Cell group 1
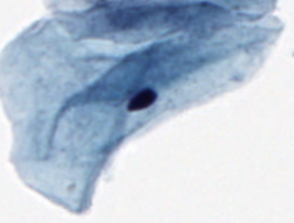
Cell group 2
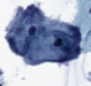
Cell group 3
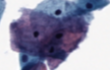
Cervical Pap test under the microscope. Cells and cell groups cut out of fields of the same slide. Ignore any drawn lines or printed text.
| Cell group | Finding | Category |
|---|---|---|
| 1 | superficial squamous cell(s) | normal cellular component |
| 2 | Gardnerella vaginalis (shift in flora suggestive of bacterial vaginosis) | organism |
| 3 | Gardnerella vaginalis (shift in flora suggestive of bacterial vaginosis) | organism |